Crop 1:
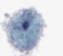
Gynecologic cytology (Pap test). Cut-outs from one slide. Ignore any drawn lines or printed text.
{"finding": "intermediate squamous cell(s)", "category": "normal cellular component"}
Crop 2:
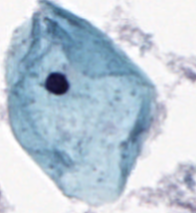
{"finding": "superficial squamous cell(s)", "category": "normal cellular component"}
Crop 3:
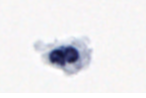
{"finding": "neutrophil(s)"}
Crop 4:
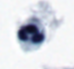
{"finding": "neutrophil(s)"}
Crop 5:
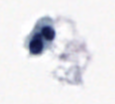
{"finding": "neutrophil(s)"}
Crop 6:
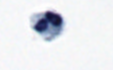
{"finding": "neutrophil(s)"}